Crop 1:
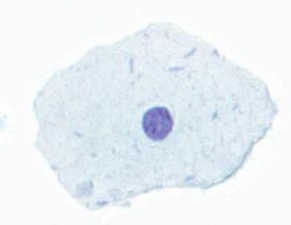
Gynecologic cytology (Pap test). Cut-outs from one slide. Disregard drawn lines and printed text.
Finding: intermediate squamous cell(s)
Category: normal cellular component
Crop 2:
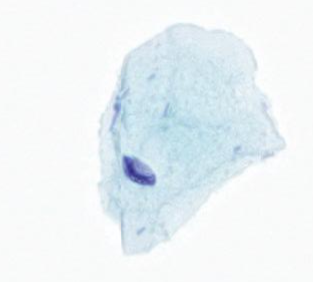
Finding: intermediate squamous cell(s)
Category: normal cellular component
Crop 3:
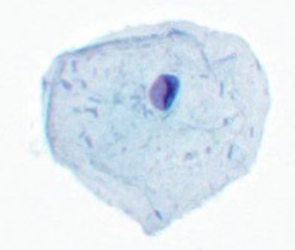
Finding: intermediate squamous cell(s)
Category: normal cellular component
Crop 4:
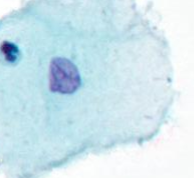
Finding: intermediate squamous cell(s)
Category: normal cellular component
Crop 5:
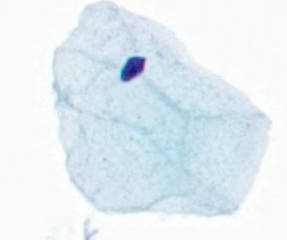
Finding: superficial squamous cell(s)
Category: normal cellular component
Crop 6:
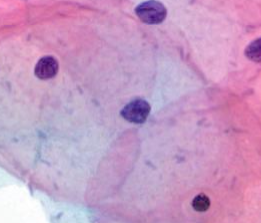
Finding: superficial squamous cell(s)
Category: normal cellular component